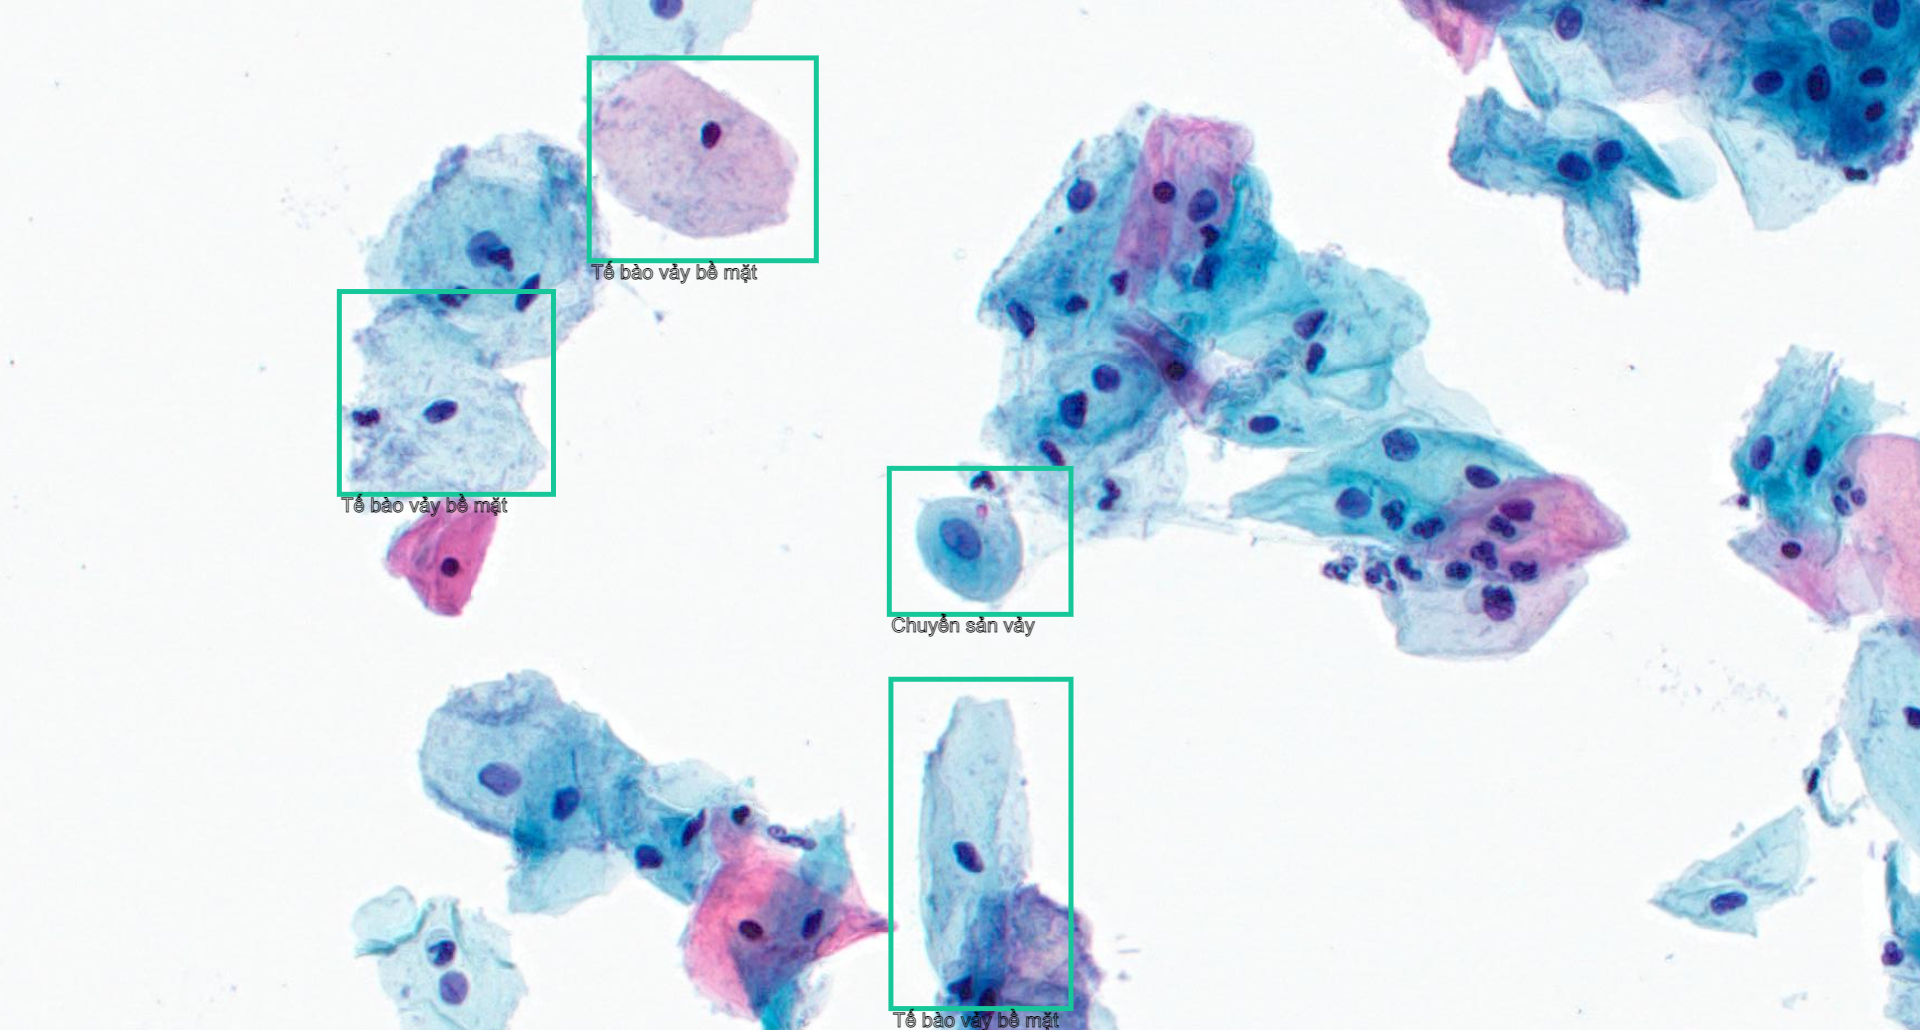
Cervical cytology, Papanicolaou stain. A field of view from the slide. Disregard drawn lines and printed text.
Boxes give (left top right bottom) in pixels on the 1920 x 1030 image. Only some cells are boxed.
Superficial squamous cell(s) at (268 466 577 658)
Superficial squamous cell(s) at (339 292 553 494)
Superficial squamous cell(s) at (523 29 875 277)
Superficial squamous cell(s) at (589 58 816 261)
Squamous metaplasia at (853 453 1074 661)
Squamous metaplasia at (889 468 1071 614)
Superficial squamous cell(s) at (891 679 1071 1009)
Superficial squamous cell(s) at (1115 111 1249 266)